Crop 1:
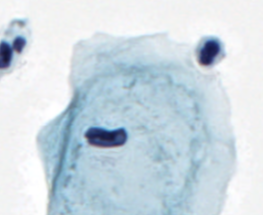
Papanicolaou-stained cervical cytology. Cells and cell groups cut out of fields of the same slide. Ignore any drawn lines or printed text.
{"finding": "superficial squamous cell(s)", "category": "normal cellular component"}
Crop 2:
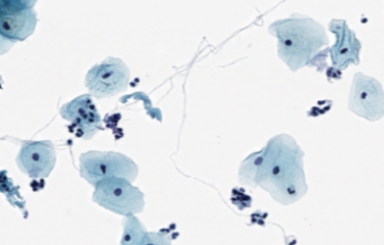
{"finding": "Candida spp.", "category": "organism"}
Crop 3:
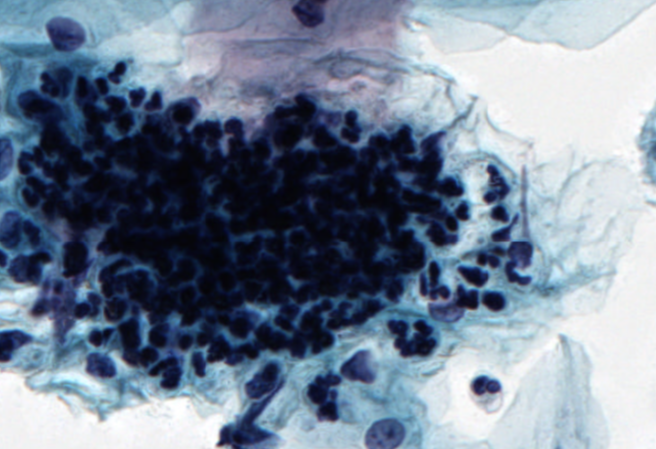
{"finding": "Candida spp.", "category": "organism"}